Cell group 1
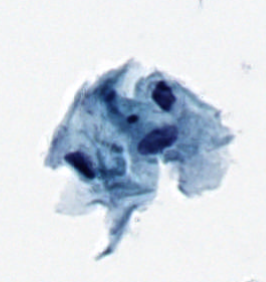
Cervical cytology, Papanicolaou stain.
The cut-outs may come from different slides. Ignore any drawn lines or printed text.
Squamous metaplasia.
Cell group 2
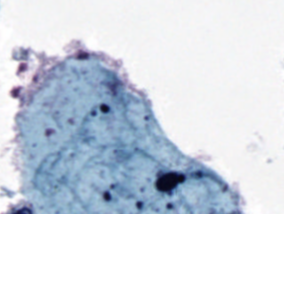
Superficial squamous cell(s).
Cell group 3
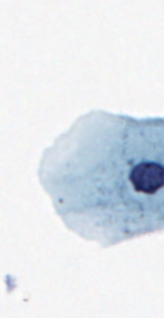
Intermediate squamous cell(s).
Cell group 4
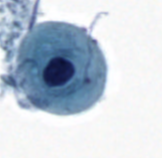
The finding here is squamous metaplasia.
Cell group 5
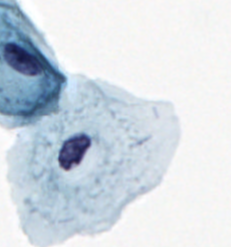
Intermediate squamous cell(s).
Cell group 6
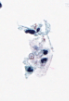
Read as polymorphonuclear neutrophil(s).